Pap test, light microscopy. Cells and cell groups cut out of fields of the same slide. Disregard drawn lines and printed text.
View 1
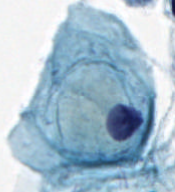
{"finding": "intermediate squamous cell(s)", "category": "normal cellular component"}
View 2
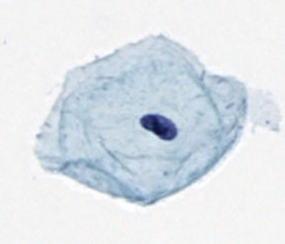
{"finding": "intermediate squamous cell(s)", "category": "normal cellular component"}
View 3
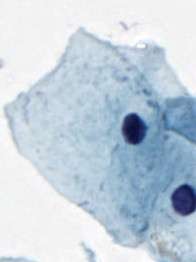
{"finding": "superficial squamous cell(s)", "category": "normal cellular component"}